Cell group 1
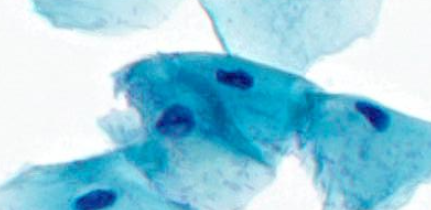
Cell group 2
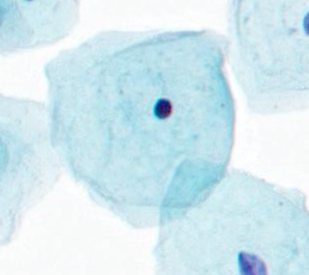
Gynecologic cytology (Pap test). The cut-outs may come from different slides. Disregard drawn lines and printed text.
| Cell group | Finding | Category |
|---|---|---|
| 1 | superficial squamous cell(s) | normal cellular component |
| 2 | superficial squamous cell(s) | normal cellular component |